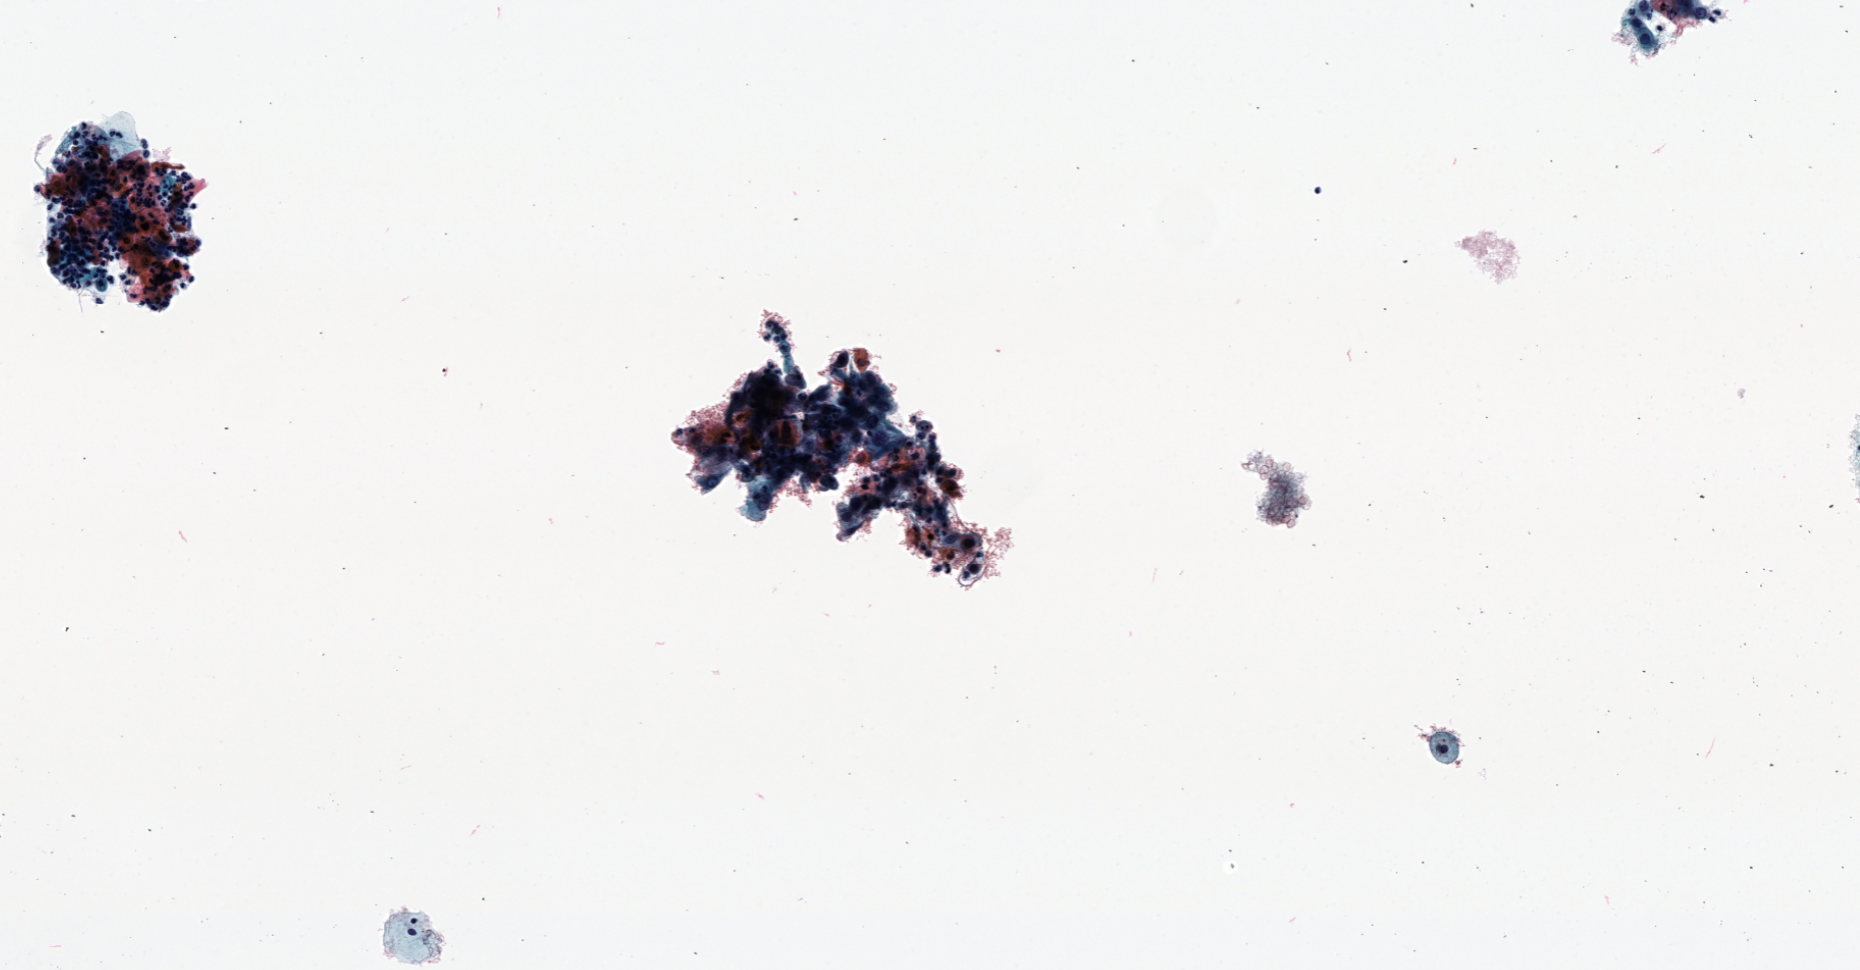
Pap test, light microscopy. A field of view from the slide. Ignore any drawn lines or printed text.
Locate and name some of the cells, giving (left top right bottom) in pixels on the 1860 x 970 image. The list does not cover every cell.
1. Squamous metaplasia: (1389 694 1507 819)
2. High-grade squamous intraepithelial lesion (HSIL): (1598 0 1724 89)